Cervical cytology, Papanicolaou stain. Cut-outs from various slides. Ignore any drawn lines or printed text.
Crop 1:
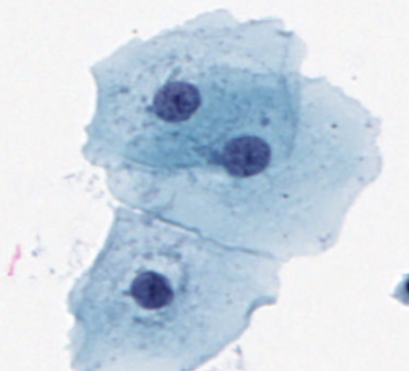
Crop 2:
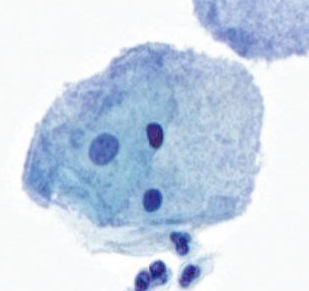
Crop 1: intermediate squamous cell(s)
Crop 2: Gardnerella vaginalis (shift in flora suggestive of bacterial vaginosis)